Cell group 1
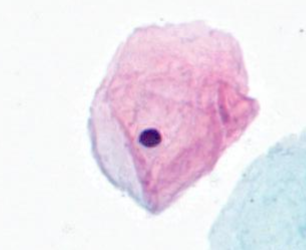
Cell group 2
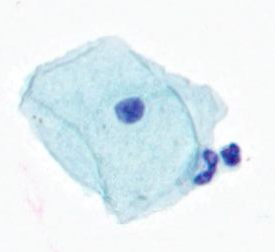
Cervical Pap test under the microscope.
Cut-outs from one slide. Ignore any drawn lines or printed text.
Cell group 1: superficial squamous cell(s)
Cell group 2: intermediate squamous cell(s)